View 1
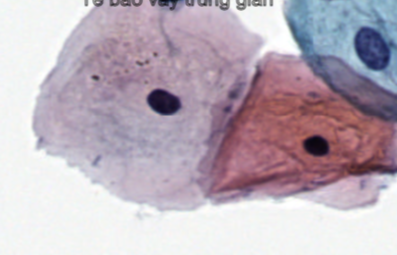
Cervical Pap test under the microscope.
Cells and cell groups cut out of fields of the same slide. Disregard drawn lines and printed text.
Superficial squamous cell(s). Category: normal cellular component.
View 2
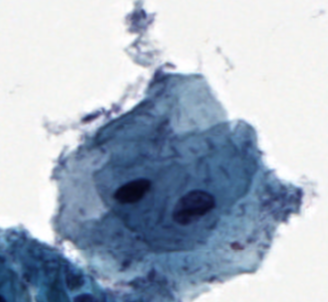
This shows intermediate squamous cell(s).
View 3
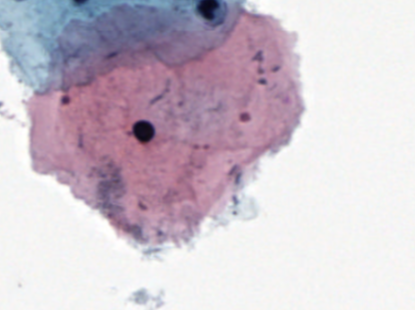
This shows superficial squamous cell(s).